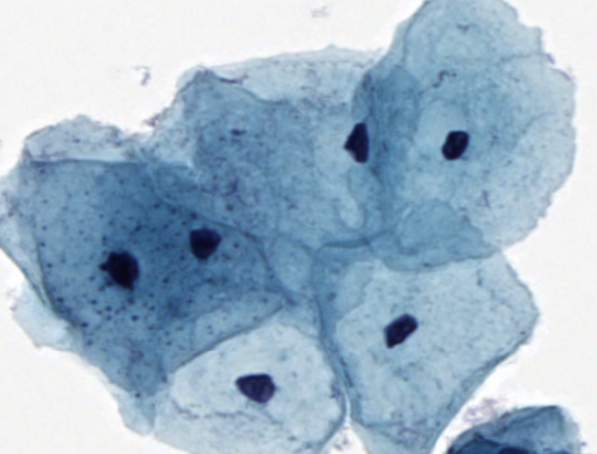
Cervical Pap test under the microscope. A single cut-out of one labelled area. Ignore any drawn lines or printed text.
Read as superficial squamous cell(s).